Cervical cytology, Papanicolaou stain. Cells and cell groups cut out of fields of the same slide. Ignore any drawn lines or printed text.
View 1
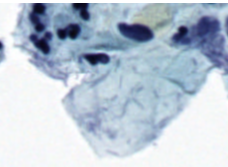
This shows superficial squamous cell(s).
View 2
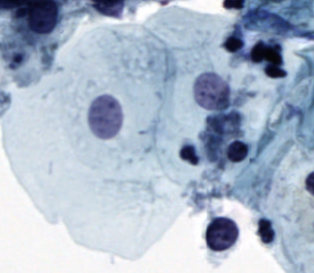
Interpretation: intermediate squamous cell(s).
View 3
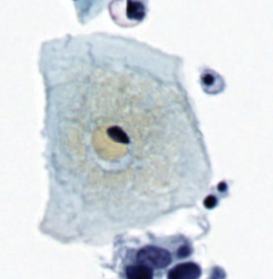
Read as superficial squamous cell(s).
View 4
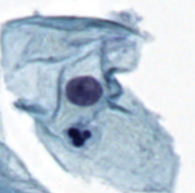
Seen here: intermediate squamous cell(s) (category: normal cellular component).
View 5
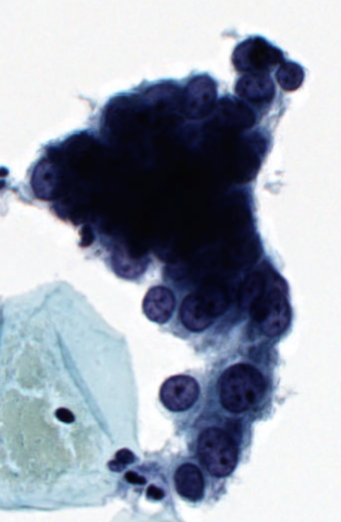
This shows ASC-H.
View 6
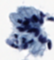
Seen here: endocervical glandular cell(s) (category: normal cellular component).